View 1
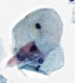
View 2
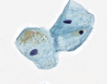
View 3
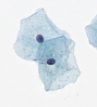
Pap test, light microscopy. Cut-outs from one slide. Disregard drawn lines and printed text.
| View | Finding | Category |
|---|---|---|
| 1 | superficial squamous cell(s) | normal cellular component |
| 2 | superficial squamous cell(s) | normal cellular component |
| 3 | superficial squamous cell(s) | normal cellular component |